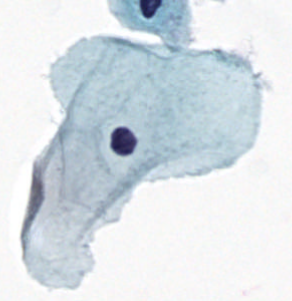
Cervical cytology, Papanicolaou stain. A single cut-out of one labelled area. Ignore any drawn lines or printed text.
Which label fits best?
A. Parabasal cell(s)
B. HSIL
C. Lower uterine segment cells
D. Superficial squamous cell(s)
D. Superficial squamous cell(s)